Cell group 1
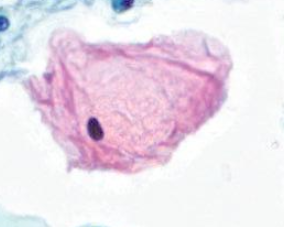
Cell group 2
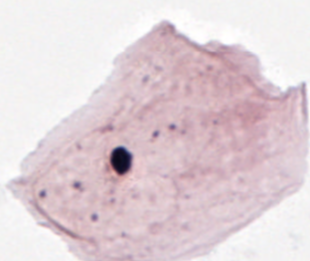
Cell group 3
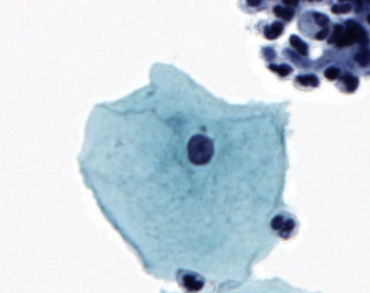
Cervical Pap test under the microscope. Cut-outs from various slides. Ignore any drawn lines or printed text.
Cell group 1: superficial squamous cell(s)
Cell group 2: superficial squamous cell(s)
Cell group 3: intermediate squamous cell(s)